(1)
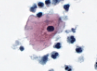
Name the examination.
Cervical Pap test under the microscope.
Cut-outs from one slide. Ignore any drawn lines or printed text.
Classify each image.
Squamous cell(s) with a perinuclear halo.
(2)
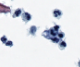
The finding here is Trichomonas vaginalis.
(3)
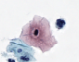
Squamous cell(s) with a perinuclear halo.
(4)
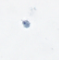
The finding here is Trichomonas vaginalis.